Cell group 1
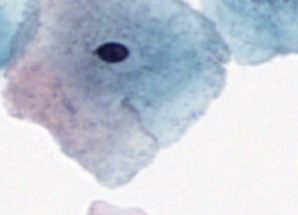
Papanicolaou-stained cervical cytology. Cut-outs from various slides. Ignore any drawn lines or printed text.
This shows superficial squamous cell(s).
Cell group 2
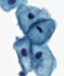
Pregnancy-associated change.
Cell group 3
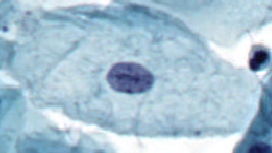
The finding here is intermediate squamous cell(s).